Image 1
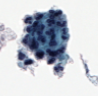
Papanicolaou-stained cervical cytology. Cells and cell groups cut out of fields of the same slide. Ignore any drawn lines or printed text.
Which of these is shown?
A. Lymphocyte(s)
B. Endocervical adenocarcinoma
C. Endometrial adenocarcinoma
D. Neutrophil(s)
D. Neutrophil(s)
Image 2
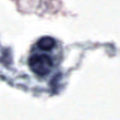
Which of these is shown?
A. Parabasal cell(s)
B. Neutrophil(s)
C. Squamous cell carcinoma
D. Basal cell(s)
B. Neutrophil(s)